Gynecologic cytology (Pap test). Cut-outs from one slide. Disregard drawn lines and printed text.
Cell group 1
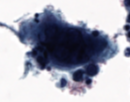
This shows HSV-infected cell(s).
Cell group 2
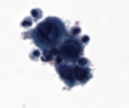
Interpretation: HSV-infected cell(s).
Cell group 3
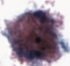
Read as shift in flora suggestive of bacterial vaginosis.